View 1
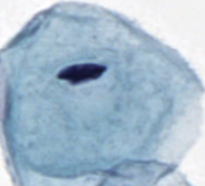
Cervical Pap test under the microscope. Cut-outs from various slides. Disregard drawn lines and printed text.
Finding: superficial squamous cell(s)
Category: normal cellular component
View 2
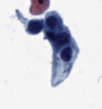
Finding: ASC-H
Category: epithelial cell abnormality, squamous
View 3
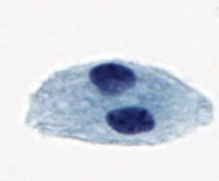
Finding: parabasal cell(s)
Category: normal cellular component
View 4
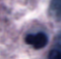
Finding: neutrophil(s)
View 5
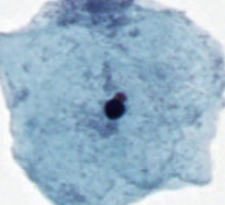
Finding: superficial squamous cell(s)
Category: normal cellular component
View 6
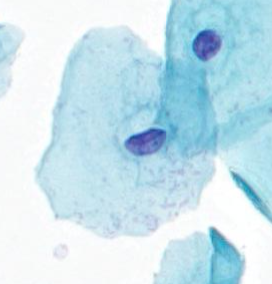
Finding: intermediate squamous cell(s)
Category: normal cellular component